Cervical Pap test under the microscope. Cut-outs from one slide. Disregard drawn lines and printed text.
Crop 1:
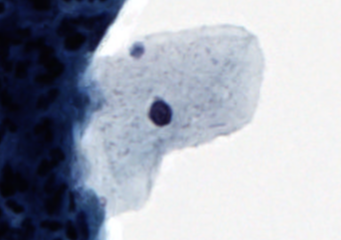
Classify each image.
Superficial squamous cell(s). Category: normal cellular component.
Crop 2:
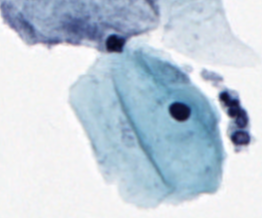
The finding here is superficial squamous cell(s).
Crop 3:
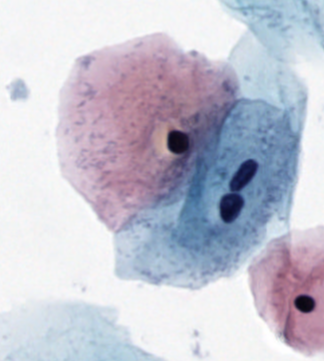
Read as superficial squamous cell(s).
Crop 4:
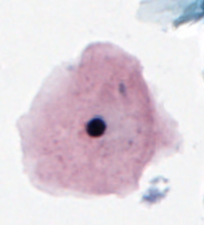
Seen here: superficial squamous cell(s) (category: normal cellular component).